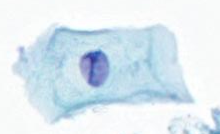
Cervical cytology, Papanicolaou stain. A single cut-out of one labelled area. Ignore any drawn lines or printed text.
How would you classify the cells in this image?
The finding here is atypical squamous cells of undetermined significance (ASC-US).